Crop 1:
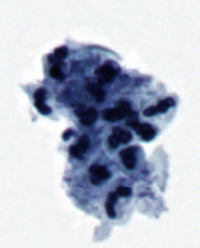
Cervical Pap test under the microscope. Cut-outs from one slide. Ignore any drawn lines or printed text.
The finding here is polymorphonuclear neutrophil(s).
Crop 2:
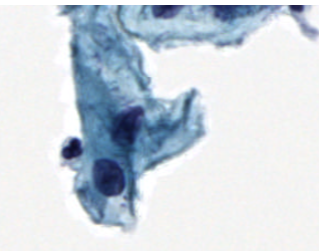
Seen here: intermediate squamous cell(s) (category: normal cellular component).
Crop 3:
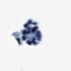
Interpretation: polymorphonuclear neutrophil(s).
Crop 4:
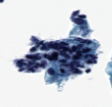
Read as polymorphonuclear neutrophil(s).
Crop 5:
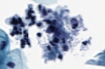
The finding here is polymorphonuclear neutrophil(s).